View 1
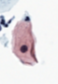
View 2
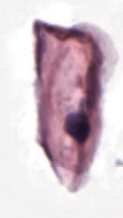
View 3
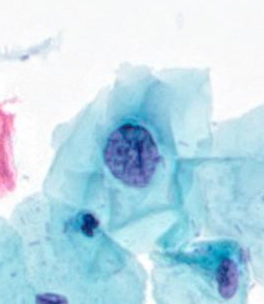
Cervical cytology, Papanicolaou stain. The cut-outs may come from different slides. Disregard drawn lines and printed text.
View 1: superficial squamous cell(s)
View 2: superficial squamous cell(s)
View 3: LSIL